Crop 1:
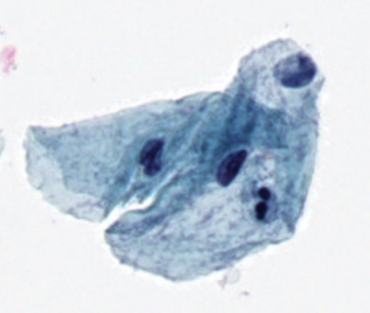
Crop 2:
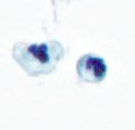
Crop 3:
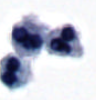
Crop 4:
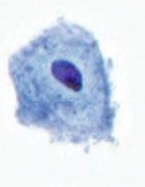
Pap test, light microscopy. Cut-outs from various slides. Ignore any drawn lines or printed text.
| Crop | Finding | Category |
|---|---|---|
| 1 | intermediate squamous cell(s) | normal cellular component |
| 2 | polymorphonuclear neutrophil(s) | - |
| 3 | polymorphonuclear neutrophil(s) | - |
| 4 | shift in flora suggestive of bacterial vaginosis | organism |